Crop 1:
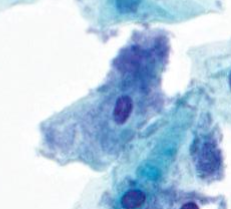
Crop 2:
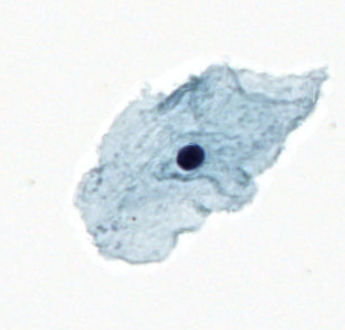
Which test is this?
Pap test, light microscopy.
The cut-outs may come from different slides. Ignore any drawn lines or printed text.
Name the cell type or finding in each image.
Crop 1: Gardnerella vaginalis
Crop 2: superficial squamous cell(s)